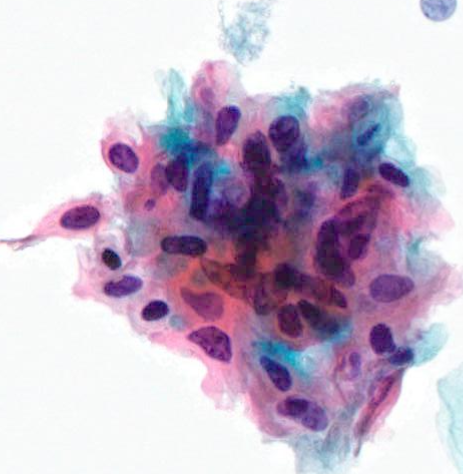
Papanicolaou-stained cervical cytology.
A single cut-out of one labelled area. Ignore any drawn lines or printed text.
Interpretation: high-grade squamous intraepithelial lesion (HSIL).